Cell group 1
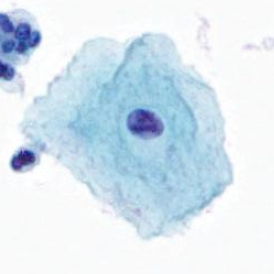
Cervical Pap test under the microscope.
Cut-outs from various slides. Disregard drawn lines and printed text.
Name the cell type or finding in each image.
This shows intermediate squamous cell(s).
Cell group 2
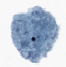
Seen here: shift in flora suggestive of bacterial vaginosis (category: organism).
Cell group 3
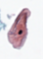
Interpretation: superficial squamous cell(s).
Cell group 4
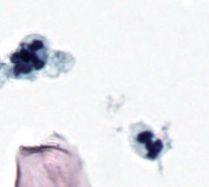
The finding here is neutrophil(s).
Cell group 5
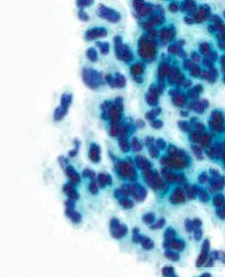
The finding here is neutrophil(s).